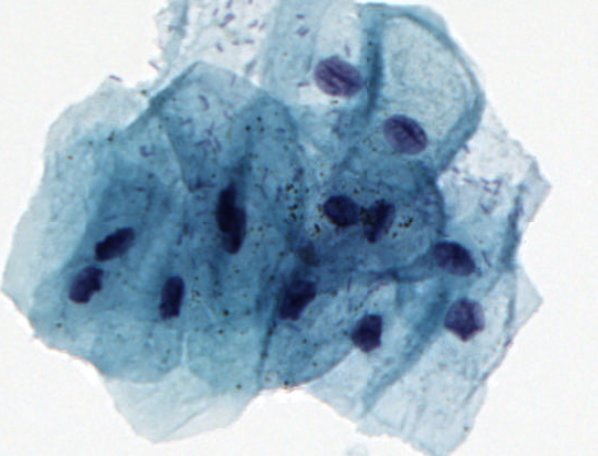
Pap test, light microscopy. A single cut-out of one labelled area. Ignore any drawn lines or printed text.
Intermediate squamous cell(s). Category: normal cellular component.